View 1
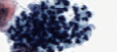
Papanicolaou-stained cervical cytology.
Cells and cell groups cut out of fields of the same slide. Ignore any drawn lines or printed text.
Polymorphonuclear neutrophil(s).
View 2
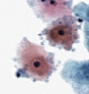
The finding here is Gardnerella vaginalis (shift in flora suggestive of bacterial vaginosis).
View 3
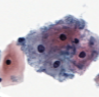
Seen here: Gardnerella vaginalis (shift in flora suggestive of bacterial vaginosis) (category: organism).
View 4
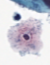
Gardnerella vaginalis (shift in flora suggestive of bacterial vaginosis). Category: organism.
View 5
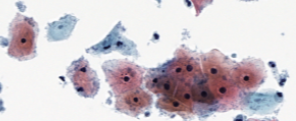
This shows Gardnerella vaginalis (shift in flora suggestive of bacterial vaginosis).